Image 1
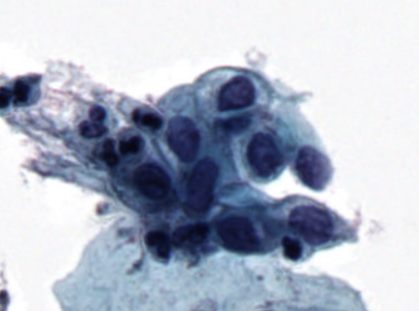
Cervical Pap test under the microscope.
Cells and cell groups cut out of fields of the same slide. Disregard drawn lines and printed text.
ASC-H. Category: epithelial cell abnormality, squamous.
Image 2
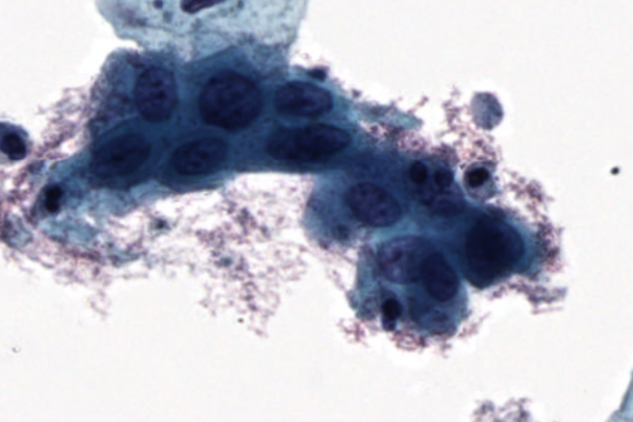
The finding here is squamous metaplasia.
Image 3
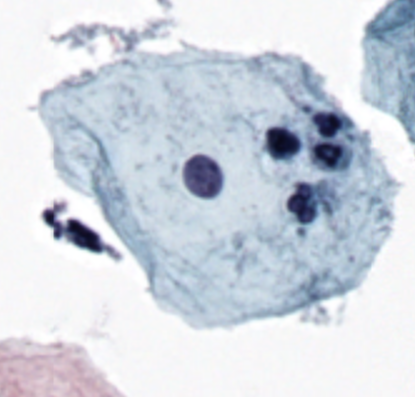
Seen here: intermediate squamous cell(s) (category: normal cellular component).
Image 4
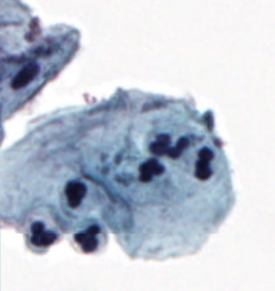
Seen here: superficial squamous cell(s) (category: normal cellular component).
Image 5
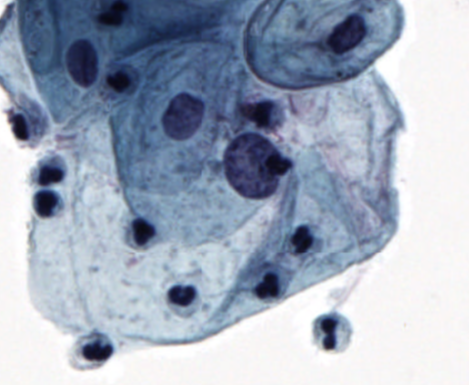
ASC-US. Category: epithelial cell abnormality, squamous.
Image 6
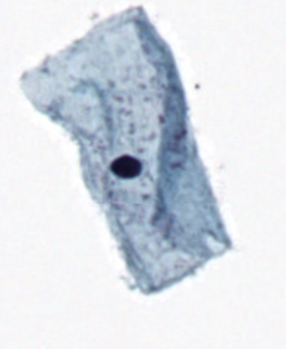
The finding here is superficial squamous cell(s).
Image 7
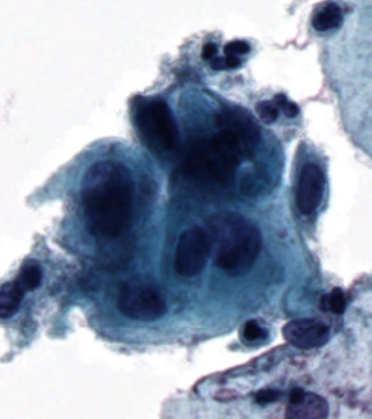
Read as ASC-H.
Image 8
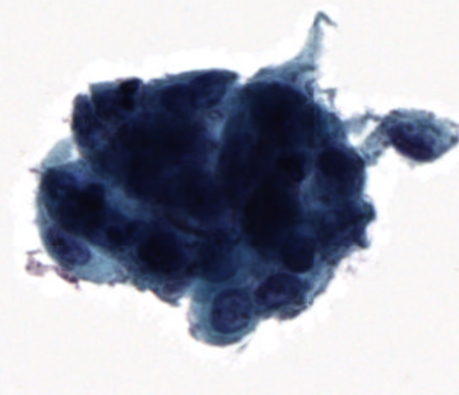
Squamous metaplasia. Category: non-neoplastic finding.